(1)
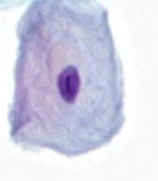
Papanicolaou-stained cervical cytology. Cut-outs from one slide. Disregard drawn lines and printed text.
Superficial squamous cell(s).
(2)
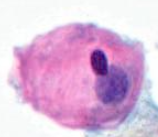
Seen here: superficial squamous cell(s) (category: normal cellular component).
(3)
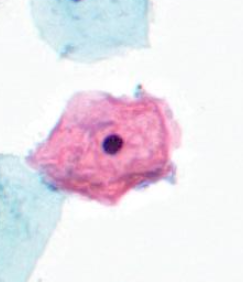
The finding here is superficial squamous cell(s).
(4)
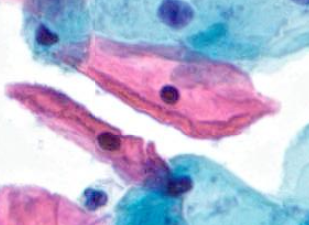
Superficial squamous cell(s). Category: normal cellular component.
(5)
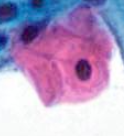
Superficial squamous cell(s).
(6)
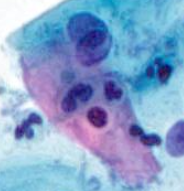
This shows superficial squamous cell(s).
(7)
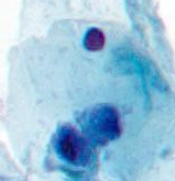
Interpretation: superficial squamous cell(s).
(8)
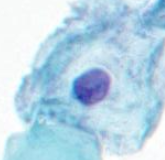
This shows Gardnerella vaginalis.